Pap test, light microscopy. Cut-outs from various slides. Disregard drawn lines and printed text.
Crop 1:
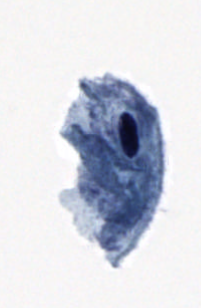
Gardnerella vaginalis. Category: organism.
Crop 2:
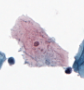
Seen here: superficial squamous cell(s) (category: normal cellular component).
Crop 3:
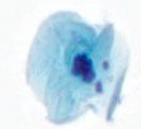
Superficial squamous cell(s).
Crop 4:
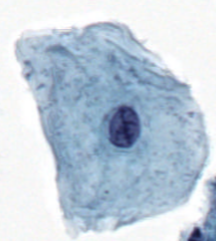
Intermediate squamous cell(s).
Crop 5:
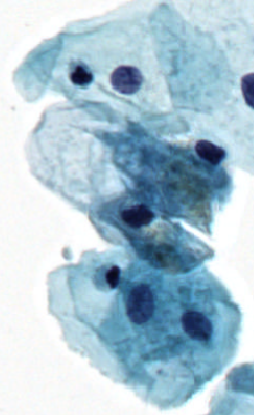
Intermediate squamous cell(s).